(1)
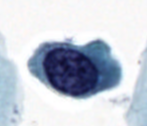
Gynecologic cytology (Pap test).
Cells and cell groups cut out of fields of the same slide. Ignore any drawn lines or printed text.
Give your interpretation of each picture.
Interpretation: high-grade squamous intraepithelial lesion (HSIL).
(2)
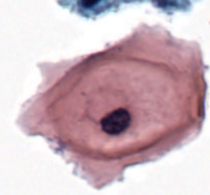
Interpretation: superficial squamous cell(s).
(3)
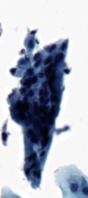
Read as endocervical cell(s).
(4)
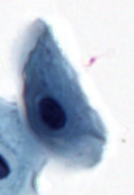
Read as atypical squamous cells of undetermined significance (ASC-US).
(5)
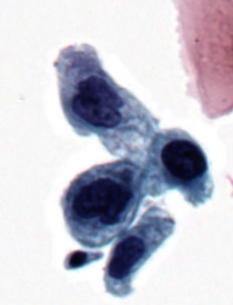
Seen here: high-grade squamous intraepithelial lesion (HSIL) (category: epithelial cell abnormality, squamous).